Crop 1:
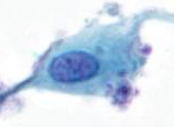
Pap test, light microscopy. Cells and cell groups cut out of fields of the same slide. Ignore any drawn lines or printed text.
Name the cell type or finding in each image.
This shows ASC-H.
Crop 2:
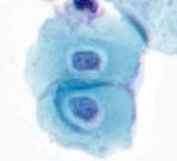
Interpretation: low-grade squamous intraepithelial lesion (LSIL).
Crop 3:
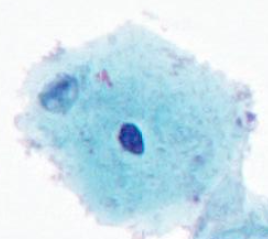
Superficial squamous cell(s).
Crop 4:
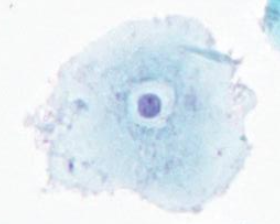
Read as squamous cell(s) with a perinuclear halo.
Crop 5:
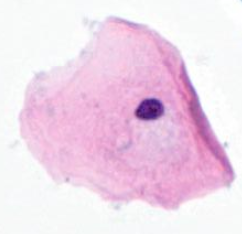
The finding here is superficial squamous cell(s).